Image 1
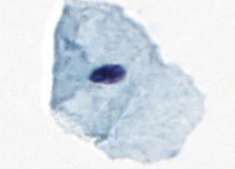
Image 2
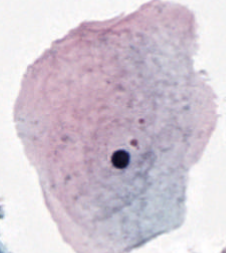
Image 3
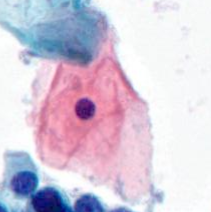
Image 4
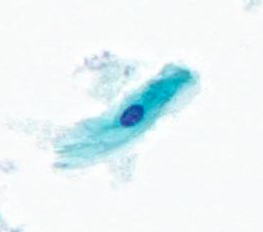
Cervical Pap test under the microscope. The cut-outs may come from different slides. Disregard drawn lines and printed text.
Image 1: intermediate squamous cell(s)
Image 2: superficial squamous cell(s)
Image 3: superficial squamous cell(s)
Image 4: superficial squamous cell(s)